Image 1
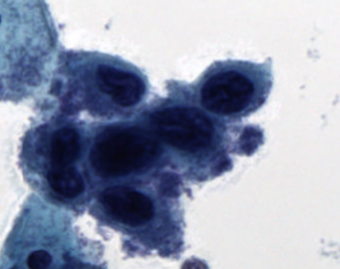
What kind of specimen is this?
Cervical cytology, Papanicolaou stain.
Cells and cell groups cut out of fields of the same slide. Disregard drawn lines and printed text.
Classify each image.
This shows atypical squamous cells, cannot exclude HSIL (ASC-H).
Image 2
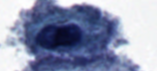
Seen here: atypical squamous cells of undetermined significance (ASC-US) (category: epithelial cell abnormality, squamous).
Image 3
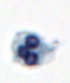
This shows polymorphonuclear neutrophil(s).
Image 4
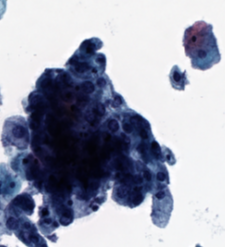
High-grade squamous intraepithelial lesion (HSIL).
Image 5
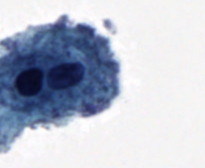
This shows squamous metaplasia.